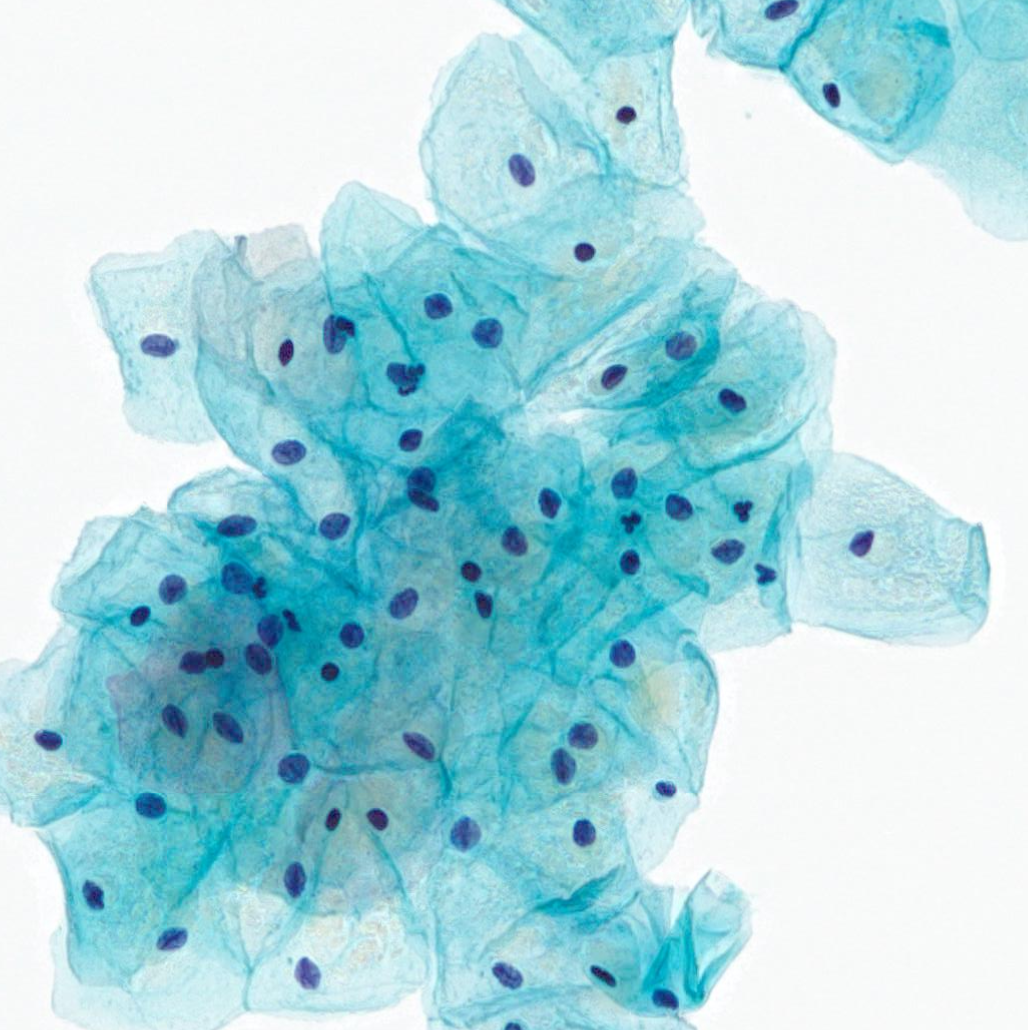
Papanicolaou-stained cervical cytology.
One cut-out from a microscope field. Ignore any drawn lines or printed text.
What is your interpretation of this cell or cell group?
The finding here is intermediate squamous cell(s).